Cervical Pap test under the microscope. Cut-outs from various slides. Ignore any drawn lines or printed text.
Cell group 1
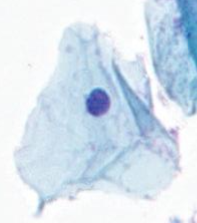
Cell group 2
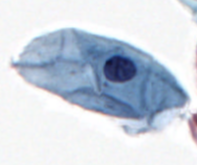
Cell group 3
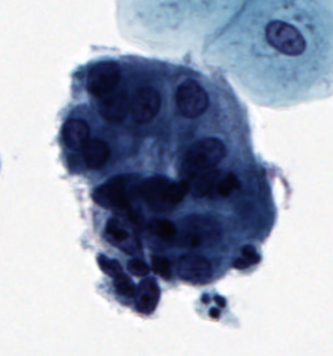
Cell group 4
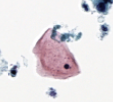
Cell group 1: intermediate squamous cell(s)
Cell group 2: intermediate squamous cell(s)
Cell group 3: endocervical cell(s)
Cell group 4: superficial squamous cell(s)